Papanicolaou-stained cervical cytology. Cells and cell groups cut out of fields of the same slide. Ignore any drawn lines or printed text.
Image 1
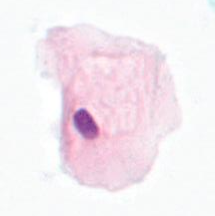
Finding: superficial squamous cell(s)
Category: normal cellular component
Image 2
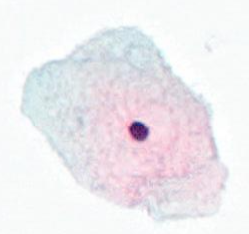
Finding: superficial squamous cell(s)
Category: normal cellular component
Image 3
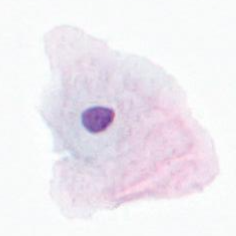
Finding: intermediate squamous cell(s)
Category: normal cellular component
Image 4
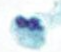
Finding: polymorphonuclear neutrophil(s)
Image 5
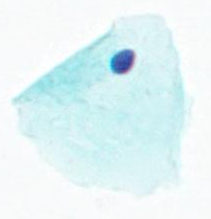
Finding: superficial squamous cell(s)
Category: normal cellular component